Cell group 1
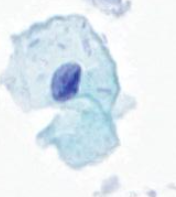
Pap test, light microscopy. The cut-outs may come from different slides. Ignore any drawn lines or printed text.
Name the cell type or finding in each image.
Intermediate squamous cell(s). Category: normal cellular component.
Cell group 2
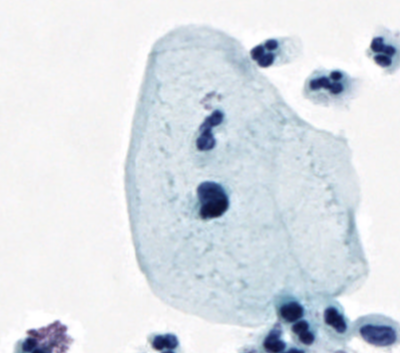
Read as intermediate squamous cell(s).